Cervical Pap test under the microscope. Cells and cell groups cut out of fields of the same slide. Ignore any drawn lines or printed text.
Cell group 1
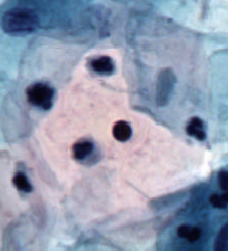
Read as superficial squamous cell(s).
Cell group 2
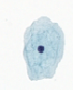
Interpretation: superficial squamous cell(s).
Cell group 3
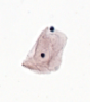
The finding here is superficial squamous cell(s).